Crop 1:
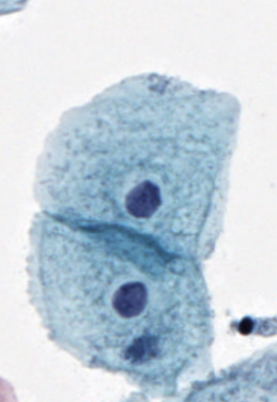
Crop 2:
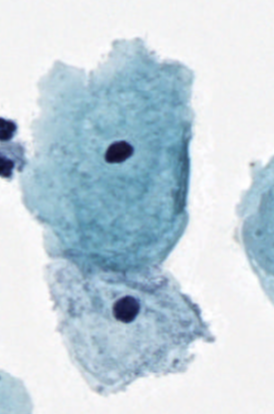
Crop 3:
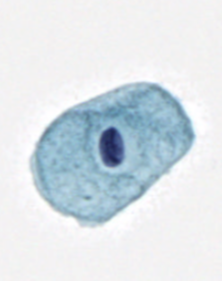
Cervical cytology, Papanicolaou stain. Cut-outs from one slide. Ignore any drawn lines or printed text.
Crop 1: intermediate squamous cell(s)
Crop 2: superficial squamous cell(s)
Crop 3: intermediate squamous cell(s)